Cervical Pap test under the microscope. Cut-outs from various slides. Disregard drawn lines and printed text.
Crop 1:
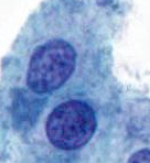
{"finding": "ASC-H", "category": "epithelial cell abnormality, squamous"}
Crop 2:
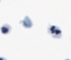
{"finding": "Trichomonas vaginalis", "category": "organism"}
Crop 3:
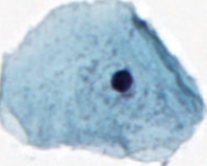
{"finding": "superficial squamous cell(s)", "category": "normal cellular component"}
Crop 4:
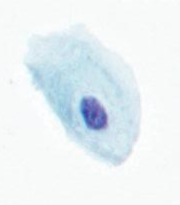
{"finding": "intermediate squamous cell(s)", "category": "normal cellular component"}